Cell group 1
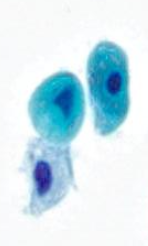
Gynecologic cytology (Pap test).
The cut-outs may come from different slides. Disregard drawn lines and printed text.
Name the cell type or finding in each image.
This shows squamous metaplasia.
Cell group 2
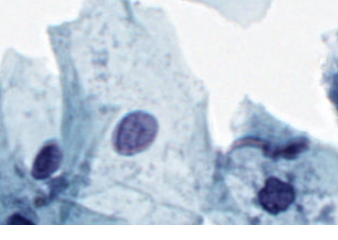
Interpretation: intermediate squamous cell(s).
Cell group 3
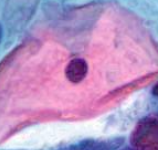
Superficial squamous cell(s).
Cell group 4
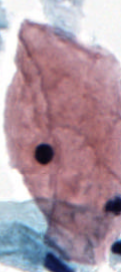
This shows superficial squamous cell(s).
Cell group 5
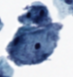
Read as Gardnerella vaginalis.
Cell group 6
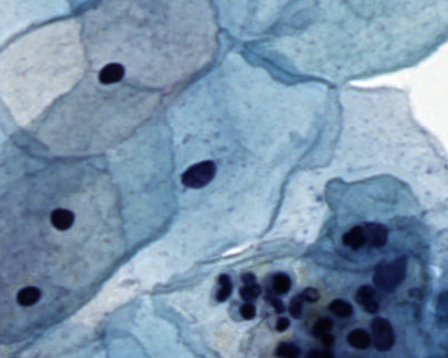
The finding here is intermediate squamous cell(s).
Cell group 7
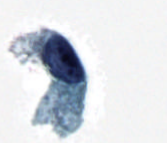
LSIL. Category: epithelial cell abnormality, squamous.
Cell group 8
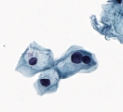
Read as LSIL.